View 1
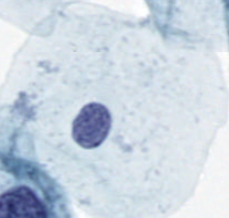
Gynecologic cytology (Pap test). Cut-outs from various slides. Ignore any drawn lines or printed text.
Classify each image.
Intermediate squamous cell(s).
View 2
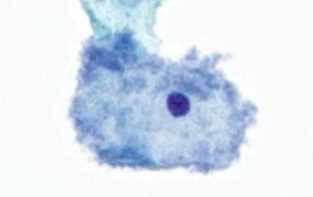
Gardnerella vaginalis.
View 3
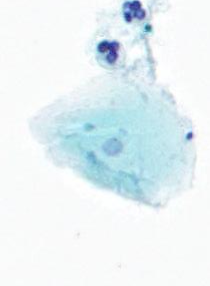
Read as superficial squamous cell(s).
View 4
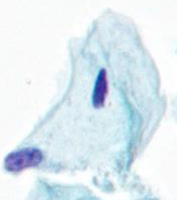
Read as intermediate squamous cell(s).
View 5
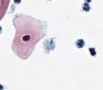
The finding here is Trichomonas vaginalis.
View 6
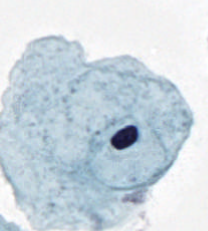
Seen here: superficial squamous cell(s) (category: normal cellular component).
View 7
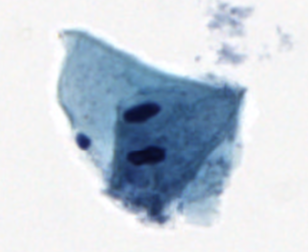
Read as superficial squamous cell(s).
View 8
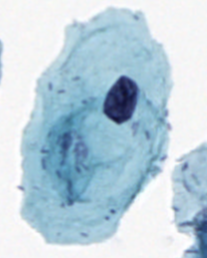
Seen here: intermediate squamous cell(s) (category: normal cellular component).